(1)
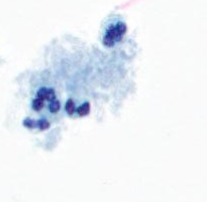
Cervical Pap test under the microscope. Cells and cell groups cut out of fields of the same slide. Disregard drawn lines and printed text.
Read as polymorphonuclear neutrophil(s).
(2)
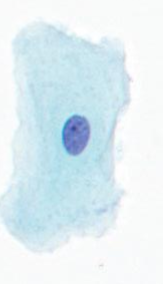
Interpretation: intermediate squamous cell(s).
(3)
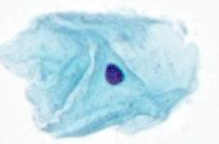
Interpretation: superficial squamous cell(s).
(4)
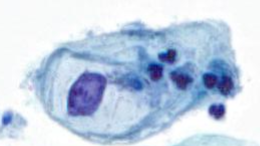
Interpretation: low-grade squamous intraepithelial lesion (LSIL).
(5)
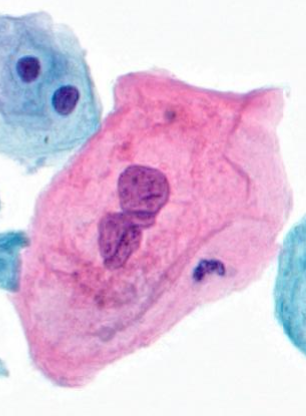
Read as ASC-US.
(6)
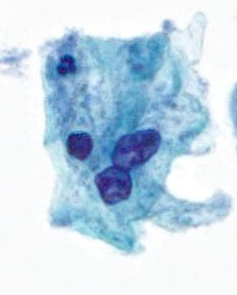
The finding here is low-grade squamous intraepithelial lesion (LSIL).